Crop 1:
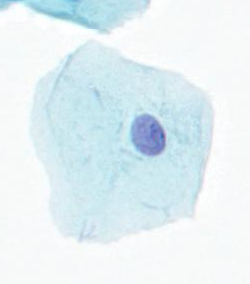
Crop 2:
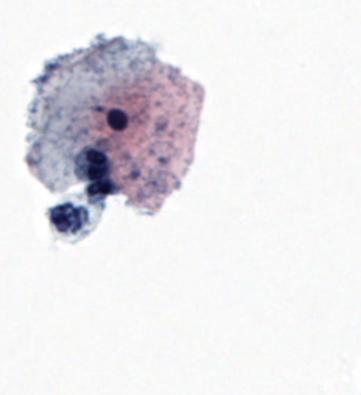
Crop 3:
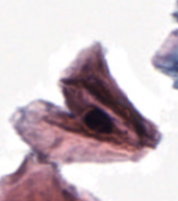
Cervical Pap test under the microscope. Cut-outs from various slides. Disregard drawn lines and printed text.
Crop 1: intermediate squamous cell(s)
Crop 2: shift in flora suggestive of bacterial vaginosis
Crop 3: superficial squamous cell(s)